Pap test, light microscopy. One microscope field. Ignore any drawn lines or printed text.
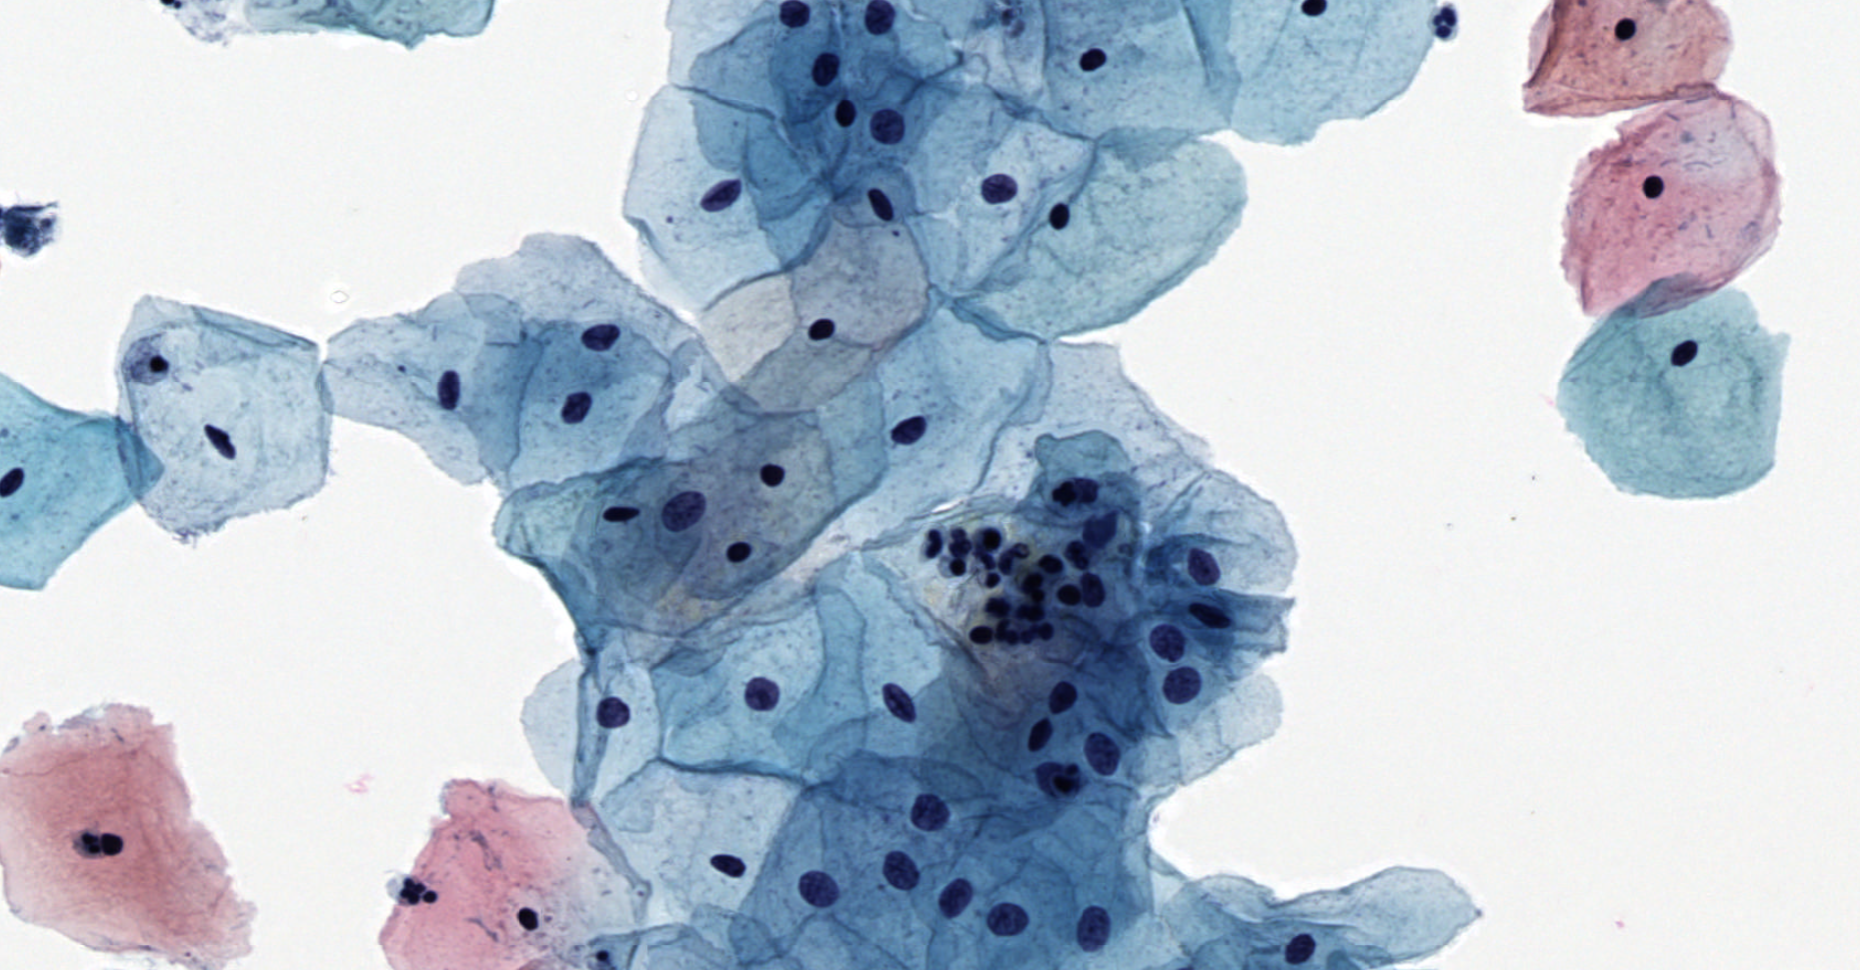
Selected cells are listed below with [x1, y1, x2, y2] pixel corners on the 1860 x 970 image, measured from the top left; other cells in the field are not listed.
- [297, 250, 579, 506]: intermediate squamous cell(s)
- [710, 257, 1158, 615]: intermediate squamous cell(s)
- [1501, 0, 1860, 547]: superficial squamous cell(s)